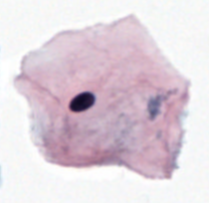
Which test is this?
Cervical cytology, Papanicolaou stain.
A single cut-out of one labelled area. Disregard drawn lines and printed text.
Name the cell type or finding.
Superficial squamous cell(s). Category: normal cellular component.